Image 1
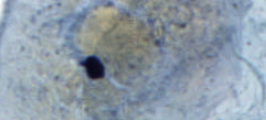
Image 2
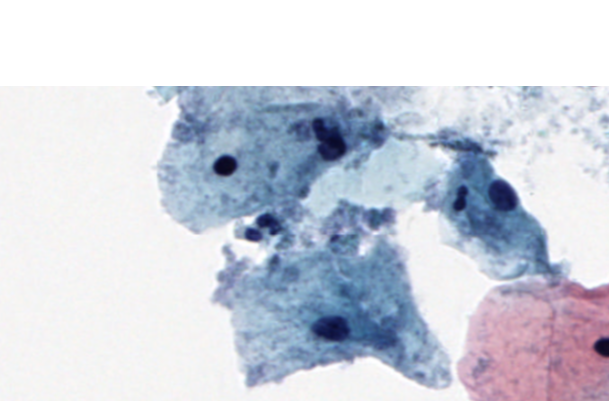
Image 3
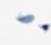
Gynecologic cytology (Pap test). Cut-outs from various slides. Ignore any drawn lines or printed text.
{"image_1": "superficial squamous cell(s)", "image_2": "Gardnerella vaginalis", "image_3": "Trichomonas vaginalis"}